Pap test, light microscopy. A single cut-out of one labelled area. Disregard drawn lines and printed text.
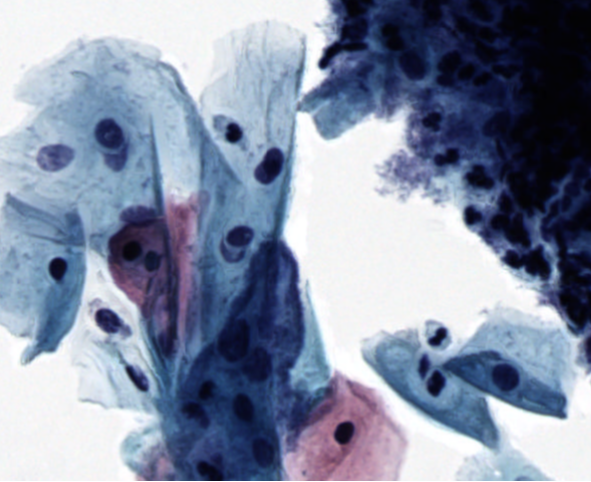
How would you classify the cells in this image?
Interpretation: superficial squamous cell(s).